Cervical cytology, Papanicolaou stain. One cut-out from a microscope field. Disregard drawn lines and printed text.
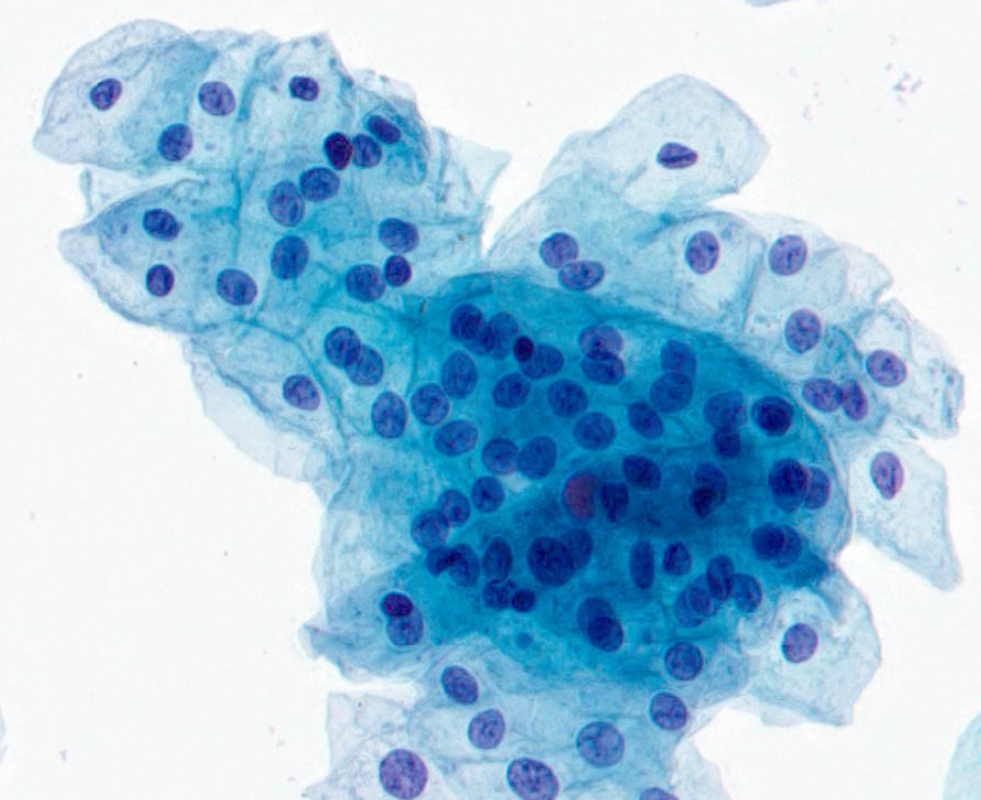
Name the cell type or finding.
Read as intermediate squamous cell(s).